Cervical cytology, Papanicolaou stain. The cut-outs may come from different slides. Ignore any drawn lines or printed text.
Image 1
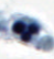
Finding: polymorphonuclear neutrophil(s)
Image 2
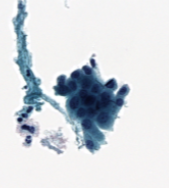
Finding: endocervical glandular cell(s)
Category: normal cellular component
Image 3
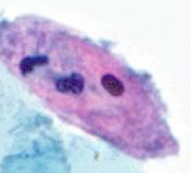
Finding: superficial squamous cell(s)
Category: normal cellular component
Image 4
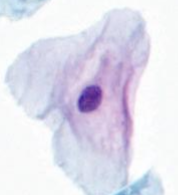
Finding: intermediate squamous cell(s)
Category: normal cellular component